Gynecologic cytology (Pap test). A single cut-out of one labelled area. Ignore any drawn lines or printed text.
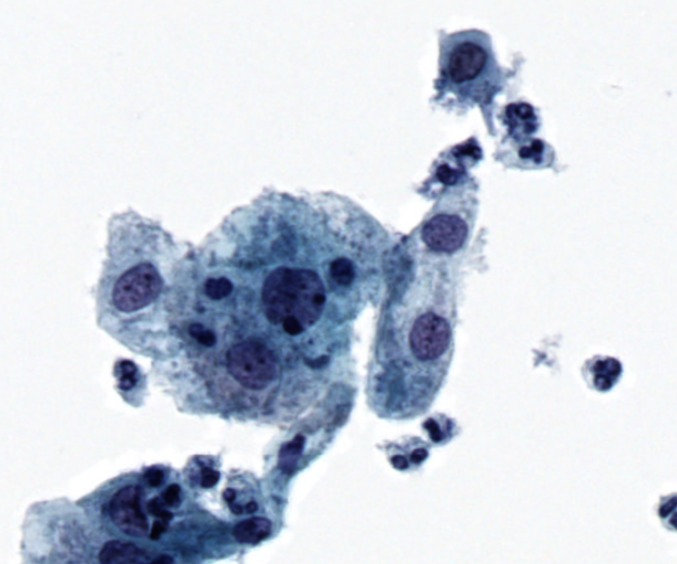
Seen here: LSIL (category: epithelial cell abnormality, squamous).